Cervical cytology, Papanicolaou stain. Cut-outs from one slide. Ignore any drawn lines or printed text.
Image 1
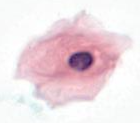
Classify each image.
This shows keratotic change.
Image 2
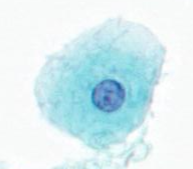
Intermediate squamous cell(s).
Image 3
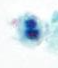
The finding here is polymorphonuclear neutrophil(s).
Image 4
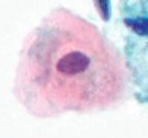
The finding here is keratotic change.
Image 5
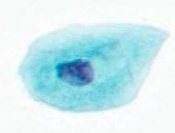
Interpretation: intermediate squamous cell(s).